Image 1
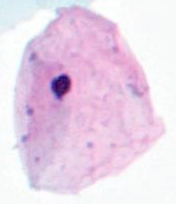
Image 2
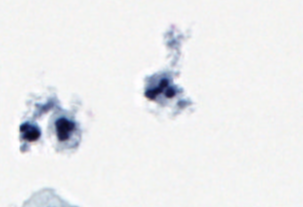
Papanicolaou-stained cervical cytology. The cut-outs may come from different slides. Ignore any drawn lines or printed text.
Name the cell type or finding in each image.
Image 1: superficial squamous cell(s)
Image 2: polymorphonuclear neutrophil(s)